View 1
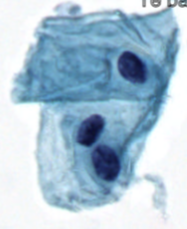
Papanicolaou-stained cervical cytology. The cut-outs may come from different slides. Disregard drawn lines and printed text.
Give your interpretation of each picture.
Interpretation: intermediate squamous cell(s).
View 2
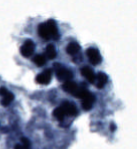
Interpretation: polymorphonuclear neutrophil(s).
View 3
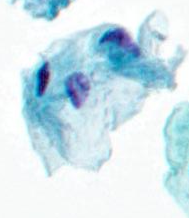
The finding here is intermediate squamous cell(s).
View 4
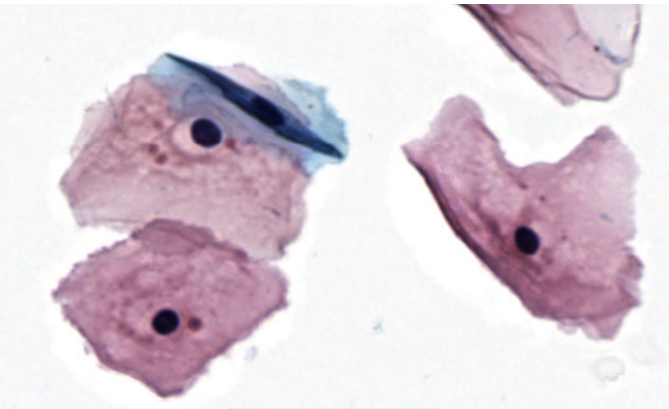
Seen here: superficial squamous cell(s) (category: normal cellular component).
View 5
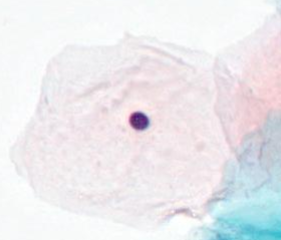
Superficial squamous cell(s).
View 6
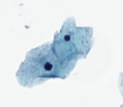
Interpretation: intermediate squamous cell(s).
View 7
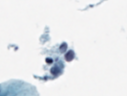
Seen here: Trichomonas vaginalis (category: organism).
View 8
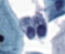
Endocervical cell(s).